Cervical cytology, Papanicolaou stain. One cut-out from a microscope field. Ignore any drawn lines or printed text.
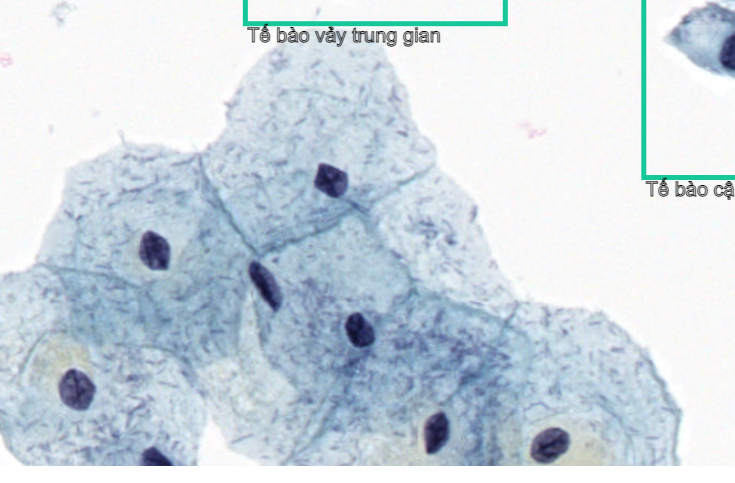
Seen here: intermediate squamous cell(s) (category: normal cellular component).